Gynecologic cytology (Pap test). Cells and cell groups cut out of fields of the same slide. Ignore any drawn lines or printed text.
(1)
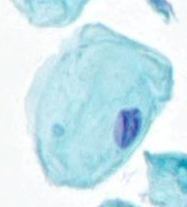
{"finding": "intermediate squamous cell(s)", "category": "normal cellular component"}
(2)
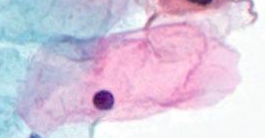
{"finding": "superficial squamous cell(s)", "category": "normal cellular component"}